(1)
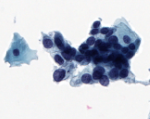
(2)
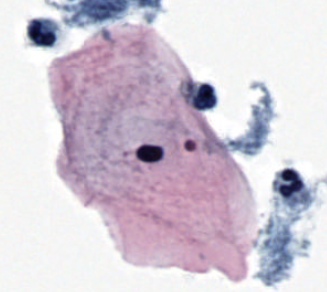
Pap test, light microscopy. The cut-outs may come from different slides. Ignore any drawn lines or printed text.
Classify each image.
Image 1: HSIL
Image 2: superficial squamous cell(s)